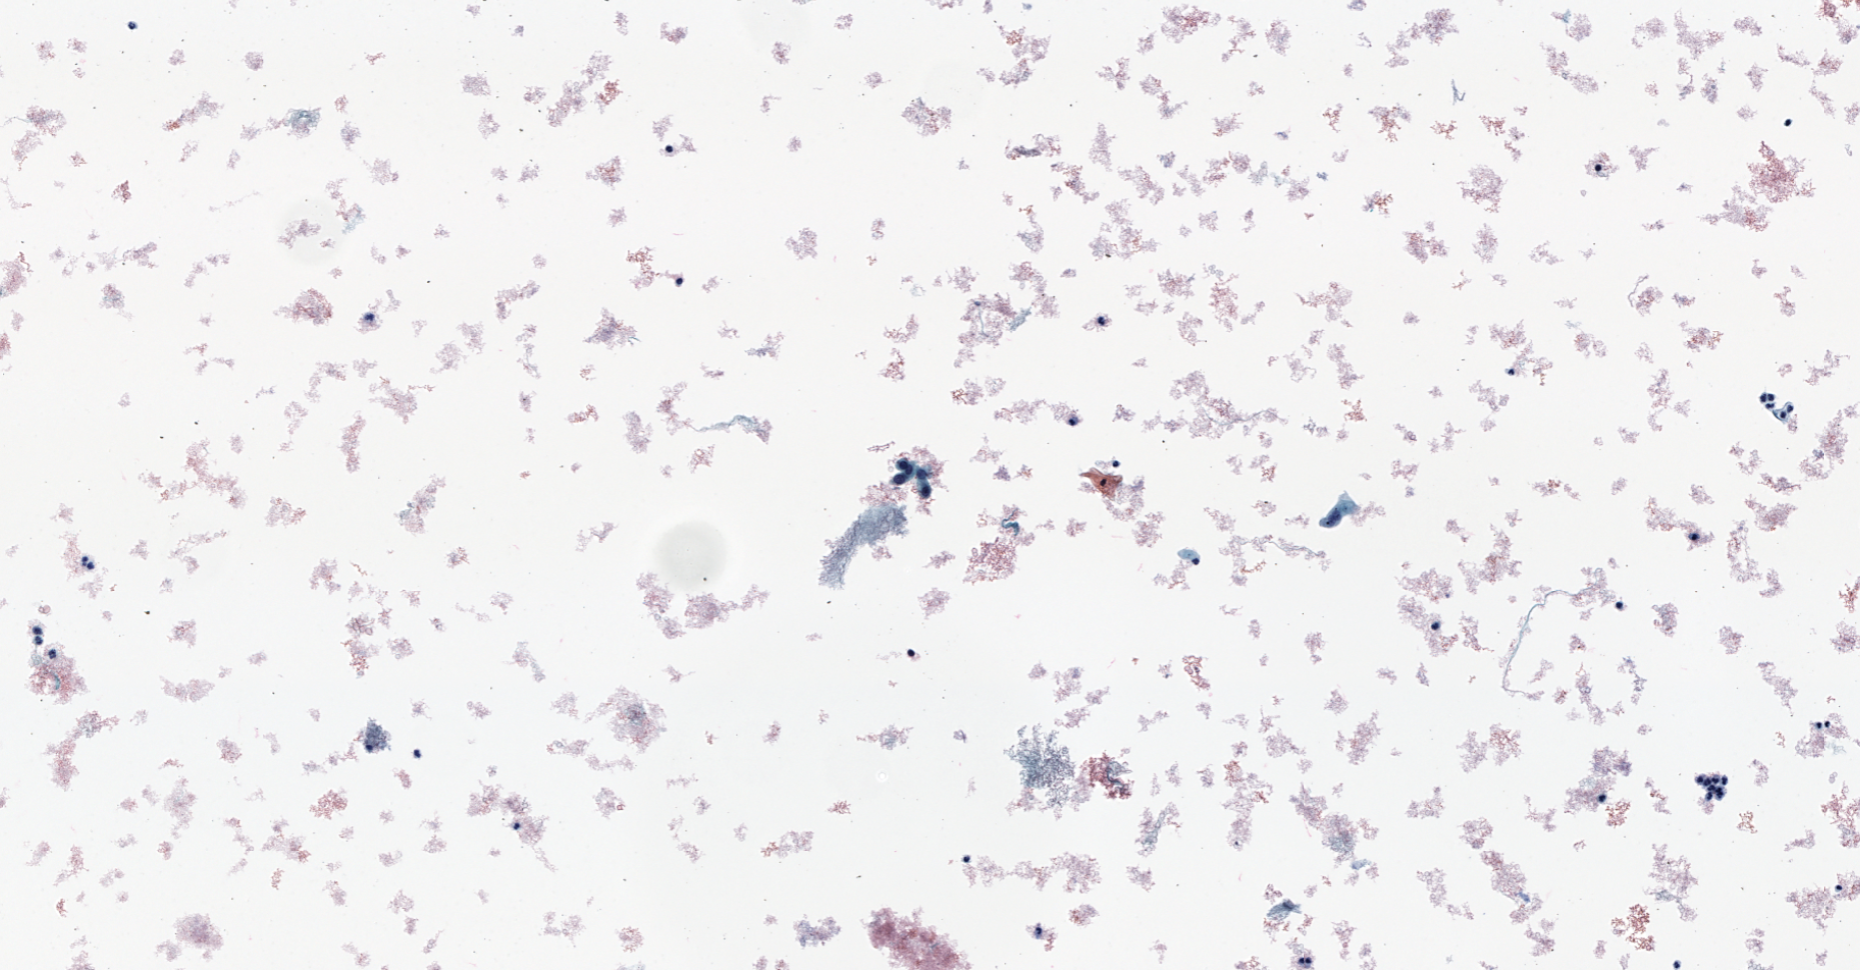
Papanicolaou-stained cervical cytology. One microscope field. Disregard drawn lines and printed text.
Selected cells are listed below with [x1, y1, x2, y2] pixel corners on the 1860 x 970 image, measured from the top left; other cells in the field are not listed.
1. Lymphocyte(s): [639, 263, 707, 314]
2. Lymphocyte(s): [642, 111, 724, 184]
3. HSIL: [869, 416, 1002, 543]
4. Lymphocyte(s): [875, 625, 945, 696]
5. Lymphocyte(s): [927, 821, 1020, 894]
6. Lymphocyte(s): [1097, 446, 1133, 483]
7. Lymphocyte(s): [1580, 148, 1624, 195]